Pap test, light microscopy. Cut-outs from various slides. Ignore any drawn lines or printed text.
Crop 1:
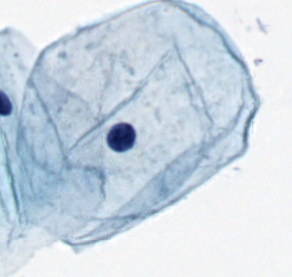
Read as superficial squamous cell(s).
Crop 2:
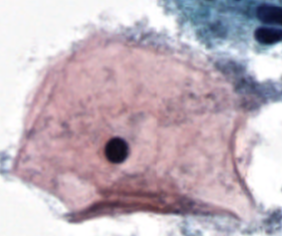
Shift in flora suggestive of bacterial vaginosis. Category: organism.